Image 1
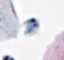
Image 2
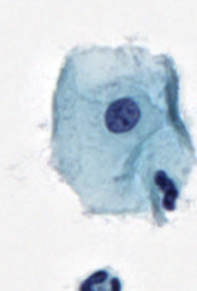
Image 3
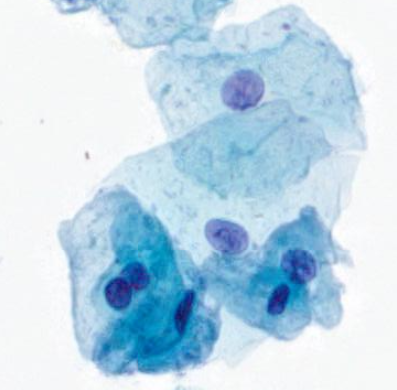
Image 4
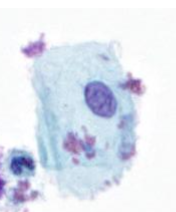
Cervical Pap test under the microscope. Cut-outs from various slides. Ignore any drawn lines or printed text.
{"image_1": "Trichomonas vaginalis", "image_2": "intermediate squamous cell(s)", "image_3": "intermediate squamous cell(s)", "image_4": "intermediate squamous cell(s)"}